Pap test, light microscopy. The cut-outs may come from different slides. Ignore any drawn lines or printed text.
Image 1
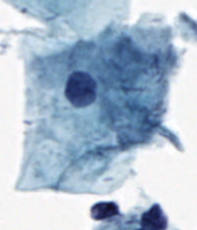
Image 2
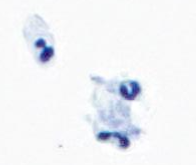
Image 1: intermediate squamous cell(s)
Image 2: polymorphonuclear neutrophil(s)